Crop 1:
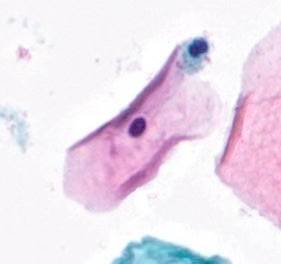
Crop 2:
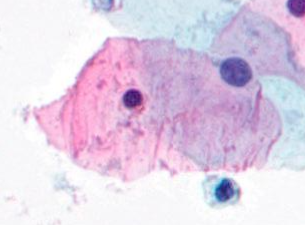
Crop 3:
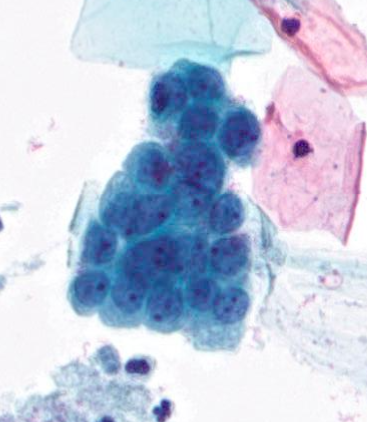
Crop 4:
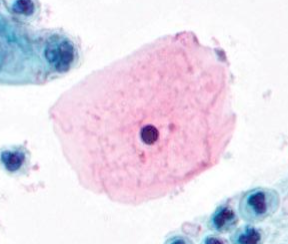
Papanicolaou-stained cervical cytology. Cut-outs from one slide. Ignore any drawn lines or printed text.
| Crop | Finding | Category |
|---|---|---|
| 1 | superficial squamous cell(s) | normal cellular component |
| 2 | superficial squamous cell(s) | normal cellular component |
| 3 | endocervical cell(s) | normal cellular component |
| 4 | superficial squamous cell(s) | normal cellular component |